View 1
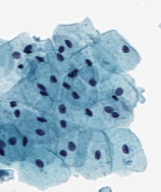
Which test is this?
Papanicolaou-stained cervical cytology.
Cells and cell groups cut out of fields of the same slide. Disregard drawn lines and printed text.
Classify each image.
Interpretation: intermediate squamous cell(s).
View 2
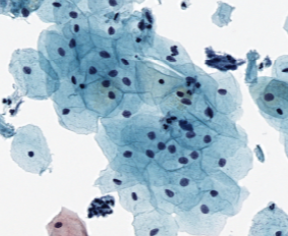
Intermediate squamous cell(s).
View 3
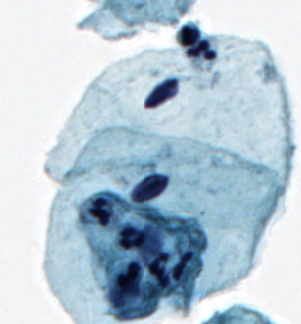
Interpretation: intermediate squamous cell(s).
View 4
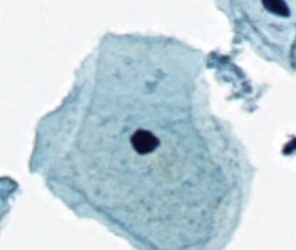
Seen here: intermediate squamous cell(s) (category: normal cellular component).
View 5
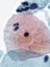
This shows superficial squamous cell(s).